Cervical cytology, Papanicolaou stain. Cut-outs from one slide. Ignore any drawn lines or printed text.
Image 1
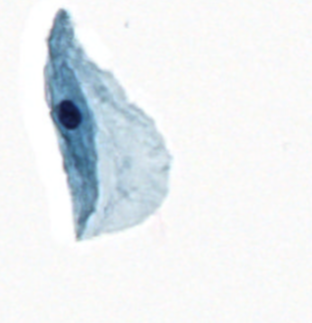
Finding: superficial squamous cell(s)
Category: normal cellular component
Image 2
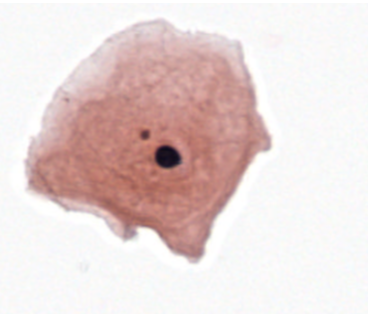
Finding: superficial squamous cell(s)
Category: normal cellular component
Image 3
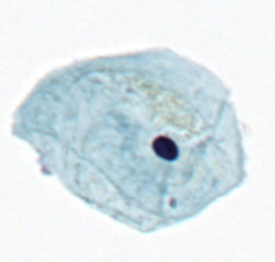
Finding: superficial squamous cell(s)
Category: normal cellular component
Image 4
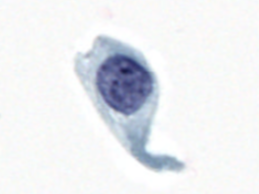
Finding: HSIL
Category: epithelial cell abnormality, squamous